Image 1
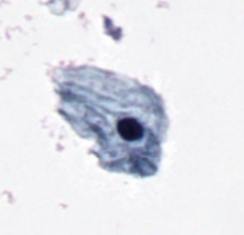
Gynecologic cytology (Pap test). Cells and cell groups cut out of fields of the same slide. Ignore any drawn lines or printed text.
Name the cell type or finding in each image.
Interpretation: superficial squamous cell(s).
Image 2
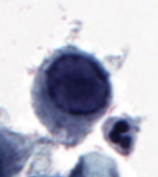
Interpretation: cell(s) infected with herpes simplex virus (HSV).
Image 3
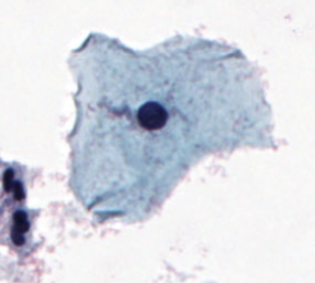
The finding here is superficial squamous cell(s).
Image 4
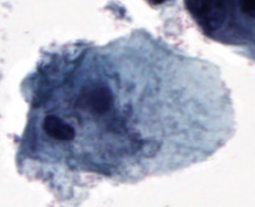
Read as superficial squamous cell(s).
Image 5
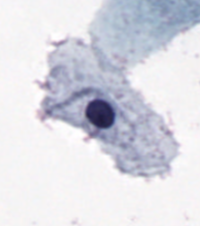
The finding here is superficial squamous cell(s).
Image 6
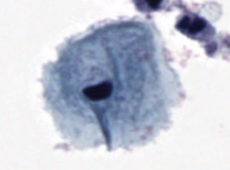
Read as superficial squamous cell(s).